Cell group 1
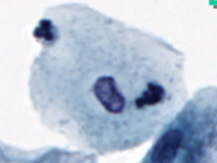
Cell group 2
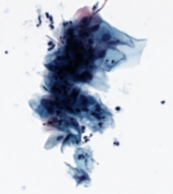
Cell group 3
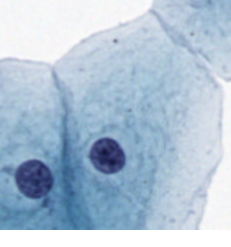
Papanicolaou-stained cervical cytology.
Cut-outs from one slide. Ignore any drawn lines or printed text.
Cell group 1: intermediate squamous cell(s)
Cell group 2: Candida spp.
Cell group 3: intermediate squamous cell(s)